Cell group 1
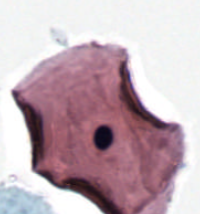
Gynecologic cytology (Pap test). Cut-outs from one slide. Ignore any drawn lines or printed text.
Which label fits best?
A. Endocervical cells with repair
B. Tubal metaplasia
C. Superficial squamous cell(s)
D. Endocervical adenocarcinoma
C. Superficial squamous cell(s)
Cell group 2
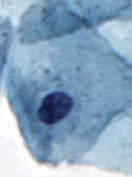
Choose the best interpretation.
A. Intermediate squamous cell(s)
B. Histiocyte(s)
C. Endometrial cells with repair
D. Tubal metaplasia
A. Intermediate squamous cell(s)